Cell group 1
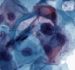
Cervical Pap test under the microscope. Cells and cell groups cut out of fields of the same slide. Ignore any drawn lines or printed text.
Finding: low-grade squamous intraepithelial lesion (LSIL)
Category: epithelial cell abnormality, squamous
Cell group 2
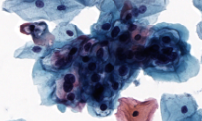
Finding: low-grade squamous intraepithelial lesion (LSIL)
Category: epithelial cell abnormality, squamous
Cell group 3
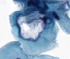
Finding: low-grade squamous intraepithelial lesion (LSIL)
Category: epithelial cell abnormality, squamous
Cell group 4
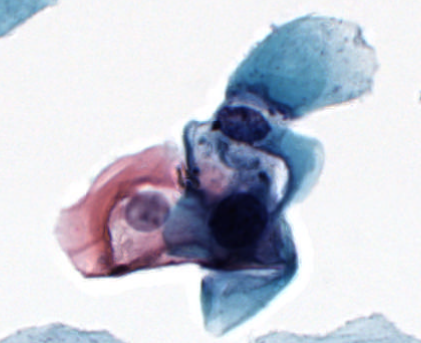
Finding: low-grade squamous intraepithelial lesion (LSIL)
Category: epithelial cell abnormality, squamous
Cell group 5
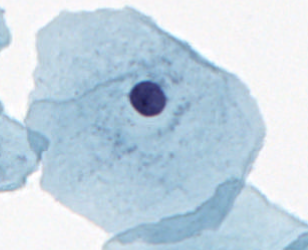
Finding: intermediate squamous cell(s)
Category: normal cellular component